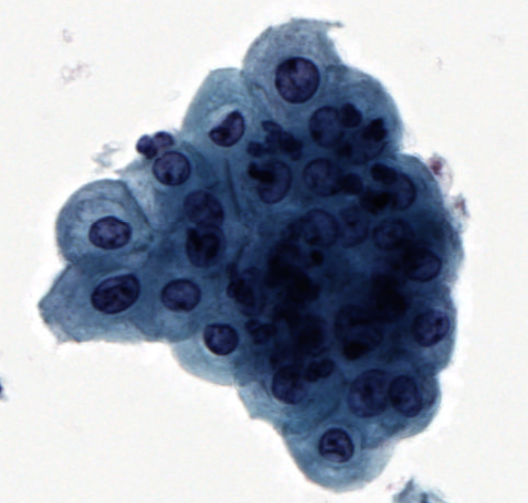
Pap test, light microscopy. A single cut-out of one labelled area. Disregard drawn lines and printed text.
The finding here is parabasal cell(s).